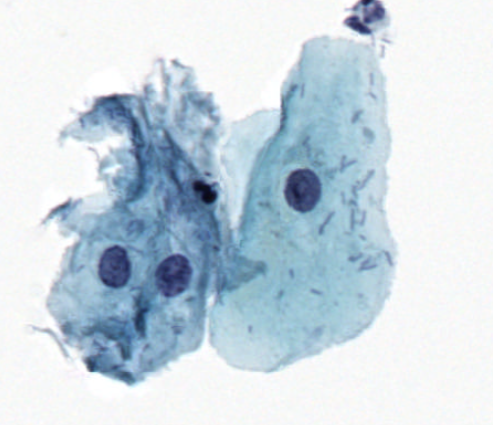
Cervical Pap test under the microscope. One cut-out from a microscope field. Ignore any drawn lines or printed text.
{"finding": "intermediate squamous cell(s)", "category": "normal cellular component"}